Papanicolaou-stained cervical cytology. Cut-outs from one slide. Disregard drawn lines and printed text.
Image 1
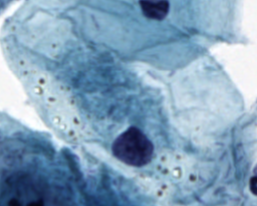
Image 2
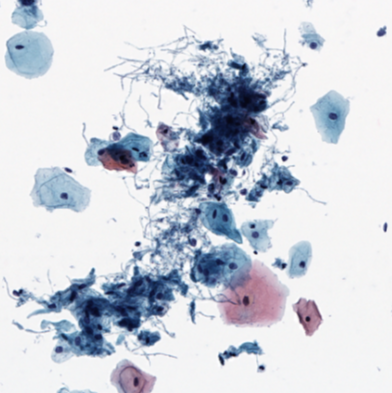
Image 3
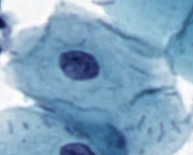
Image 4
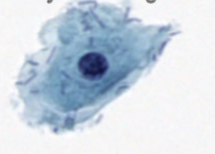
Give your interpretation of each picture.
Image 1: intermediate squamous cell(s)
Image 2: fungal organisms morphologically consistent with Candida spp.
Image 3: intermediate squamous cell(s)
Image 4: intermediate squamous cell(s)